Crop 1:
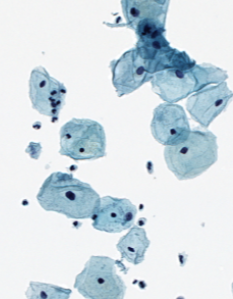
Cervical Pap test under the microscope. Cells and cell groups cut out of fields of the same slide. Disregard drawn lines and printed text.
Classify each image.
Read as intermediate squamous cell(s).
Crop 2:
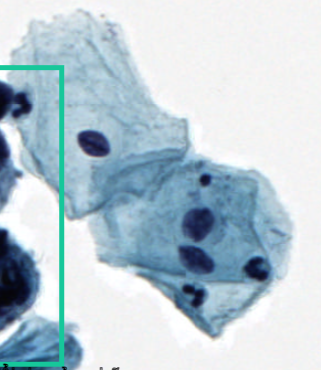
The finding here is intermediate squamous cell(s).
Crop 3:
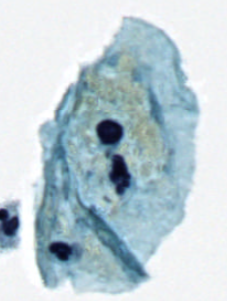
The finding here is intermediate squamous cell(s).